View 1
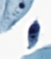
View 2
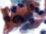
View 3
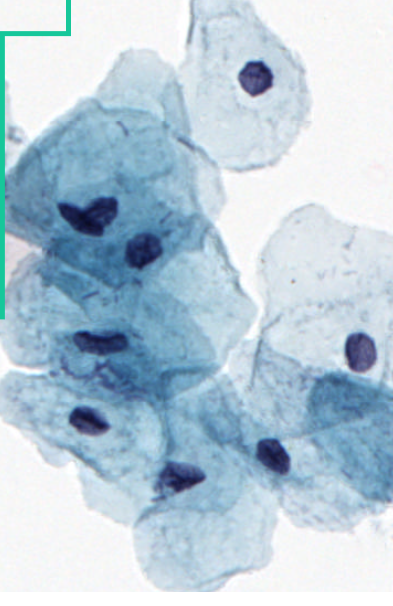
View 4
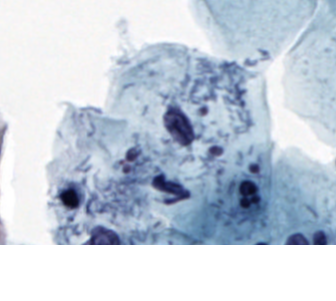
Gynecologic cytology (Pap test).
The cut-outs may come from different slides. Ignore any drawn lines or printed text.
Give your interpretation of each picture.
View 1: atypical glandular cells, favor neoplastic (AGC-FN)
View 2: ASC-H
View 3: intermediate squamous cell(s)
View 4: intermediate squamous cell(s)